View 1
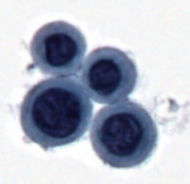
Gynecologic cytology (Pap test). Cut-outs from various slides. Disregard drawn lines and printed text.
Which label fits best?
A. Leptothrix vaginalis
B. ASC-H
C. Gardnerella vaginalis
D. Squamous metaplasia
B. ASC-H
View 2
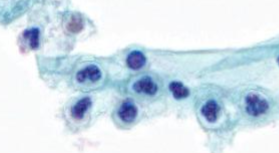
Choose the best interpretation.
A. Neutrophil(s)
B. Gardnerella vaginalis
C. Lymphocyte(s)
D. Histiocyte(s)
A. Neutrophil(s)
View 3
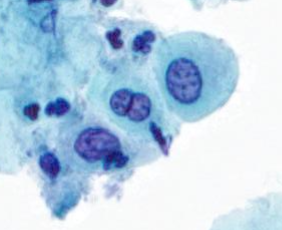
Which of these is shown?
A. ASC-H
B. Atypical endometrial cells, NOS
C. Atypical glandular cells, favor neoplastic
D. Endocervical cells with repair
A. ASC-H